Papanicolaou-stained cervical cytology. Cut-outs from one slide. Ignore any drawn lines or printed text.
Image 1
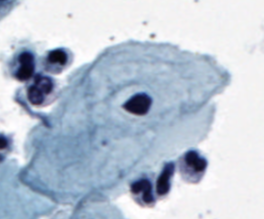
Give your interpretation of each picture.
Read as superficial squamous cell(s).
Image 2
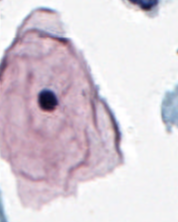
Interpretation: superficial squamous cell(s).
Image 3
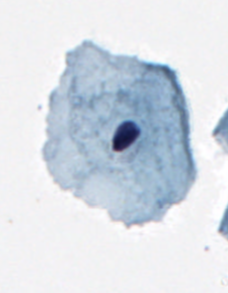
The finding here is superficial squamous cell(s).
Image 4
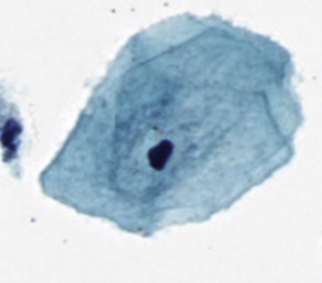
Seen here: superficial squamous cell(s) (category: normal cellular component).
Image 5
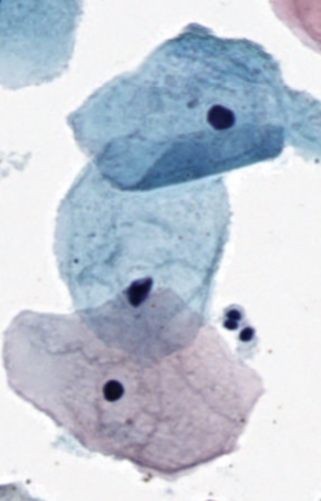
This shows superficial squamous cell(s).